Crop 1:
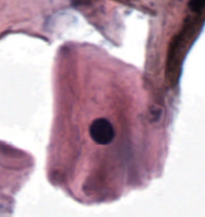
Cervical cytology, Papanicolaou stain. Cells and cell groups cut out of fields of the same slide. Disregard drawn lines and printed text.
Finding: superficial squamous cell(s)
Category: normal cellular component
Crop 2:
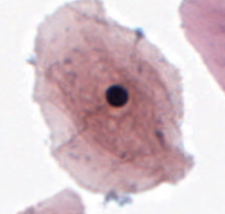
Finding: superficial squamous cell(s)
Category: normal cellular component
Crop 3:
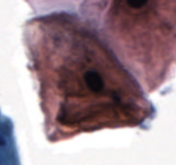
Finding: superficial squamous cell(s)
Category: normal cellular component
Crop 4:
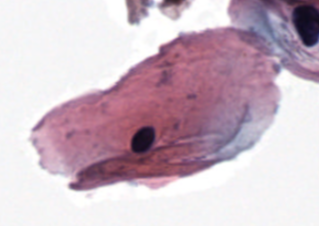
Finding: superficial squamous cell(s)
Category: normal cellular component